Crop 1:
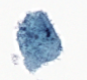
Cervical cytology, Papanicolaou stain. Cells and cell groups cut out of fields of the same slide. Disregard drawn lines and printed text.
Gardnerella vaginalis (shift in flora suggestive of bacterial vaginosis). Category: organism.
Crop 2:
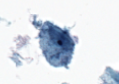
Gardnerella vaginalis (shift in flora suggestive of bacterial vaginosis).
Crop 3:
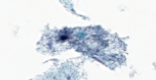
Seen here: Gardnerella vaginalis (shift in flora suggestive of bacterial vaginosis) (category: organism).
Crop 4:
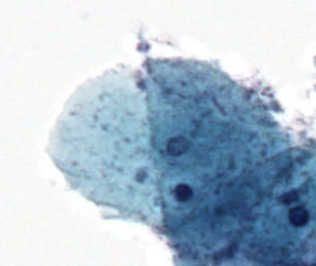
Interpretation: Gardnerella vaginalis (shift in flora suggestive of bacterial vaginosis).